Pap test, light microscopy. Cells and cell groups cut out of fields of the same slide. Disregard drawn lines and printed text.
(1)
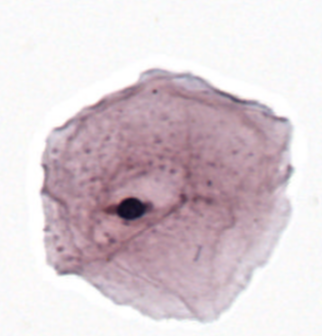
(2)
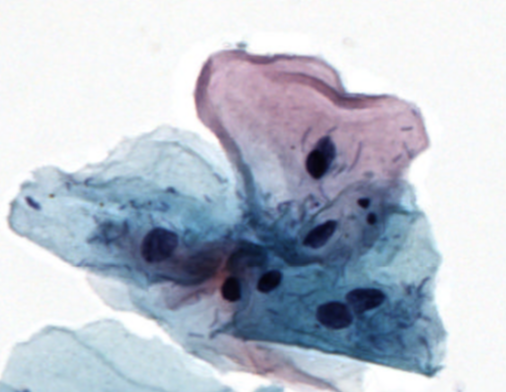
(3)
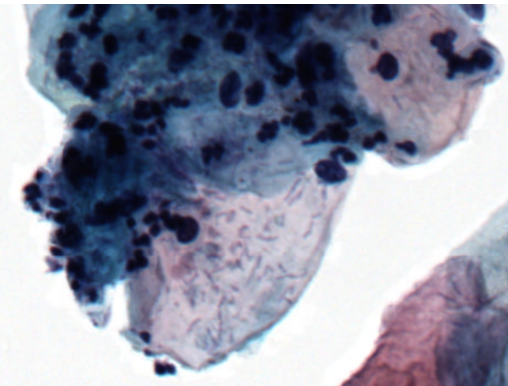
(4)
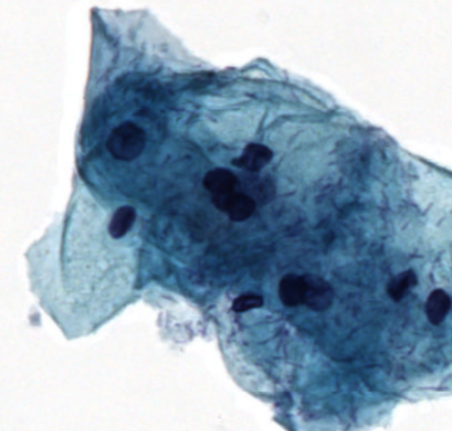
Image 1: superficial squamous cell(s)
Image 2: intermediate squamous cell(s)
Image 3: polymorphonuclear neutrophil(s)
Image 4: intermediate squamous cell(s)